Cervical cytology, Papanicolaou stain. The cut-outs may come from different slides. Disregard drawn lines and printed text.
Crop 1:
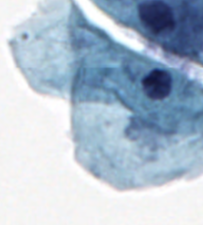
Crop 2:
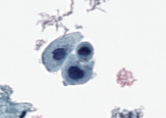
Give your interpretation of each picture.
Crop 1: superficial squamous cell(s)
Crop 2: ASC-H